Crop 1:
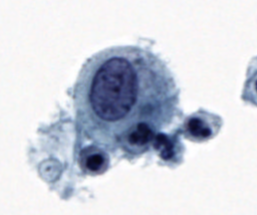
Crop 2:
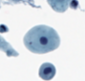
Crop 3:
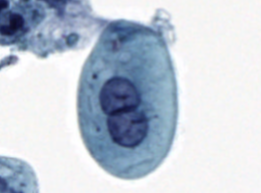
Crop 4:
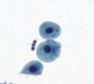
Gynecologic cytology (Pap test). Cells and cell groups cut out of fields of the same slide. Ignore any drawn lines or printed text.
Crop 1: atypical squamous cells of undetermined significance (ASC-US)
Crop 2: squamous metaplasia
Crop 3: atypical squamous cells of undetermined significance (ASC-US)
Crop 4: squamous metaplasia